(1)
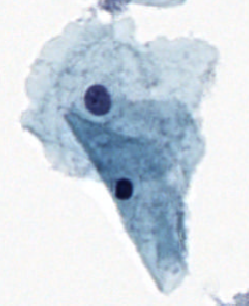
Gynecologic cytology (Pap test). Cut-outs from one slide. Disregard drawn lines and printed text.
Intermediate squamous cell(s).
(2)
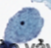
Read as shift in flora suggestive of bacterial vaginosis.
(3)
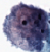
The finding here is shift in flora suggestive of bacterial vaginosis.
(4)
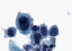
High-grade squamous intraepithelial lesion (HSIL). Category: epithelial cell abnormality, squamous.
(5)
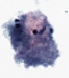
This shows shift in flora suggestive of bacterial vaginosis.
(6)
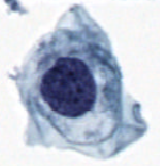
This shows atypical squamous cells, cannot exclude HSIL (ASC-H).
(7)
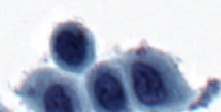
Read as high-grade squamous intraepithelial lesion (HSIL).
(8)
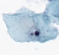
Superficial squamous cell(s).